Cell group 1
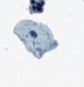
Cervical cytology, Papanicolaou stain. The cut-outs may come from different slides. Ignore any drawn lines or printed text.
Read as intermediate squamous cell(s).
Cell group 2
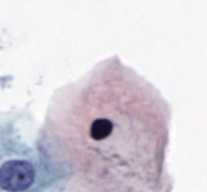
Superficial squamous cell(s). Category: normal cellular component.
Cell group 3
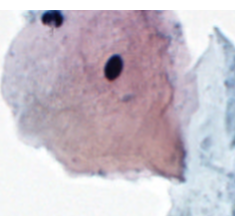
Superficial squamous cell(s).
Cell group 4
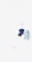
Read as polymorphonuclear neutrophil(s).